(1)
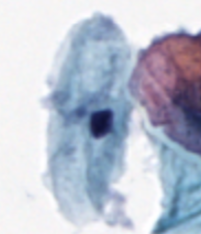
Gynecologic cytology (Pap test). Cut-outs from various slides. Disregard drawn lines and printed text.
Finding: intermediate squamous cell(s)
Category: normal cellular component
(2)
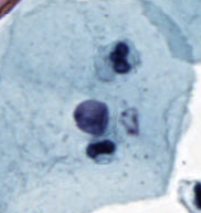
Finding: intermediate squamous cell(s)
Category: normal cellular component